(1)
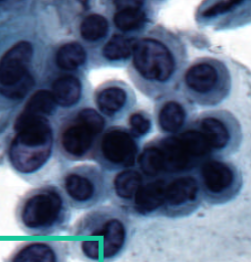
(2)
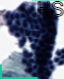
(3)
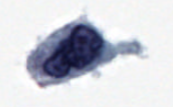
Cervical Pap test under the microscope.
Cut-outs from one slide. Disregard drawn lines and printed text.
Image 1: HSIL
Image 2: endocervical cell(s)
Image 3: HSIL